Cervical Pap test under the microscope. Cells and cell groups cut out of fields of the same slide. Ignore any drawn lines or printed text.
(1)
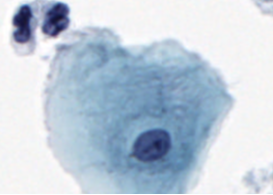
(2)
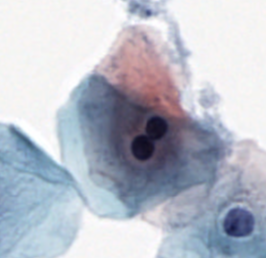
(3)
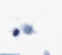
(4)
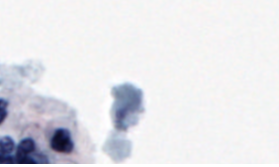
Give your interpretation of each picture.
Image 1: intermediate squamous cell(s)
Image 2: superficial squamous cell(s)
Image 3: Trichomonas vaginalis
Image 4: Trichomonas vaginalis